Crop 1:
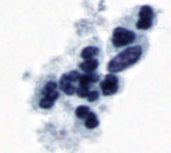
Papanicolaou-stained cervical cytology.
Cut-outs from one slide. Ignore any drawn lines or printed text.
{"finding": "neutrophil(s)"}
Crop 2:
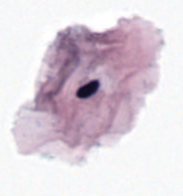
{"finding": "superficial squamous cell(s)", "category": "normal cellular component"}
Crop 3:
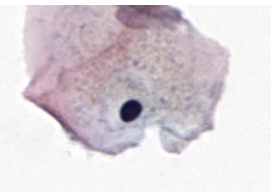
{"finding": "superficial squamous cell(s)", "category": "normal cellular component"}
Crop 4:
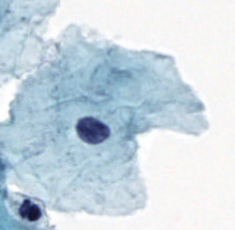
{"finding": "intermediate squamous cell(s)", "category": "normal cellular component"}
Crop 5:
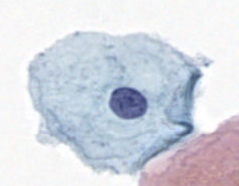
{"finding": "intermediate squamous cell(s)", "category": "normal cellular component"}
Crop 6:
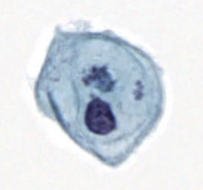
{"finding": "intermediate squamous cell(s)", "category": "normal cellular component"}